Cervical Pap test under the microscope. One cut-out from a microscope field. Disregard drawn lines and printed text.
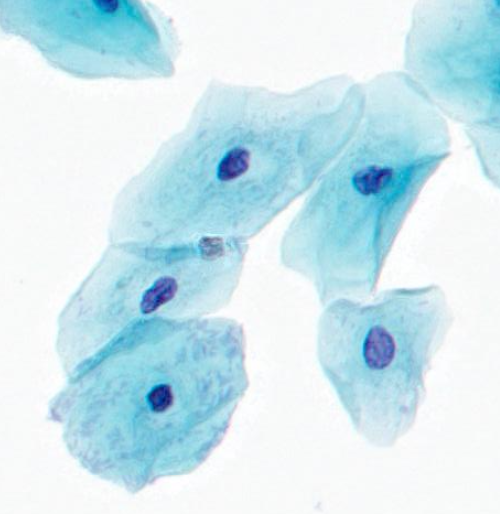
{"finding": "intermediate squamous cell(s)", "category": "normal cellular component"}